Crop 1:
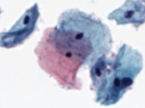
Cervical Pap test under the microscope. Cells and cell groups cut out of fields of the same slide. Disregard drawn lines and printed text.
Finding: superficial squamous cell(s)
Category: normal cellular component
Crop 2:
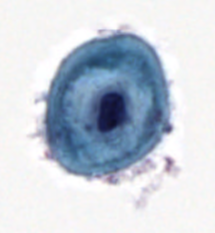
Finding: ASC-US
Category: epithelial cell abnormality, squamous